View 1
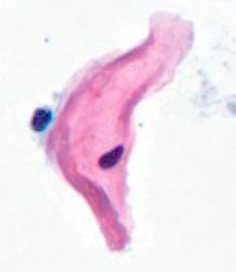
Cervical cytology, Papanicolaou stain.
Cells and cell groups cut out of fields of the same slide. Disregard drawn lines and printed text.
Interpretation: superficial squamous cell(s).
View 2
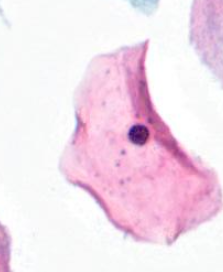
Read as superficial squamous cell(s).
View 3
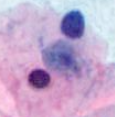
The finding here is Trichomonas vaginalis.
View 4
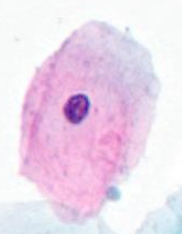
The finding here is superficial squamous cell(s).
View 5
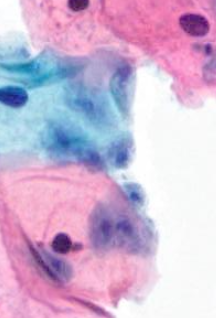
Trichomonas vaginalis. Category: organism.
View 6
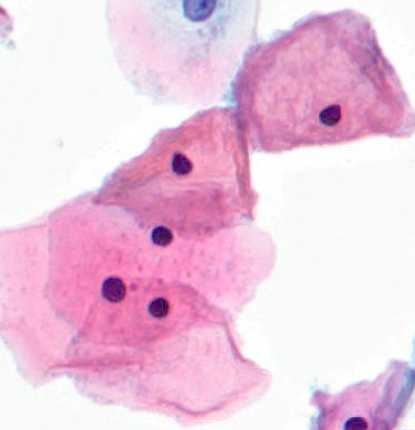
Seen here: superficial squamous cell(s) (category: normal cellular component).